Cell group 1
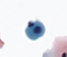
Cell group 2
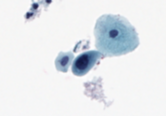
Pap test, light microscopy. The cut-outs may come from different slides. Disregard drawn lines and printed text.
Cell group 1: parabasal cell(s)
Cell group 2: high-grade squamous intraepithelial lesion (HSIL)